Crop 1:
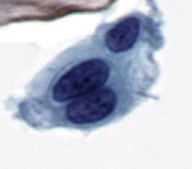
Cervical cytology, Papanicolaou stain.
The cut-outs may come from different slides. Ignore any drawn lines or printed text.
High-grade squamous intraepithelial lesion (HSIL). Category: epithelial cell abnormality, squamous.
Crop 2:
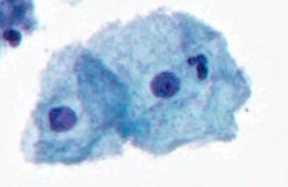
The finding here is Gardnerella vaginalis.
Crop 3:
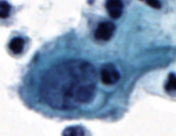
Read as low-grade squamous intraepithelial lesion (LSIL).